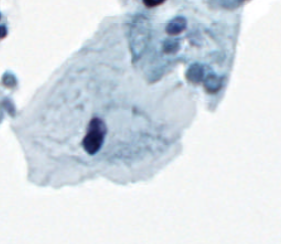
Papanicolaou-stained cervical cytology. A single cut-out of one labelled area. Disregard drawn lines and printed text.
Superficial squamous cell(s).